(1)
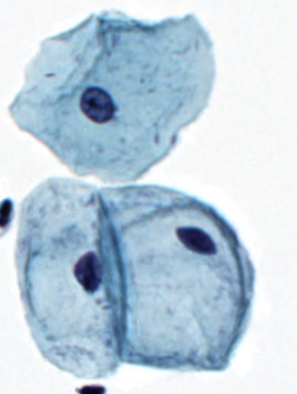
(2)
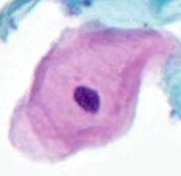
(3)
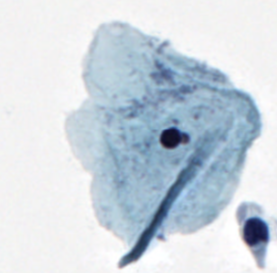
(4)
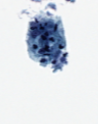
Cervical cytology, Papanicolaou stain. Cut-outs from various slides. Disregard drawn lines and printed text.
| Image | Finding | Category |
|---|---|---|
| 1 | intermediate squamous cell(s) | normal cellular component |
| 2 | superficial squamous cell(s) | normal cellular component |
| 3 | superficial squamous cell(s) | normal cellular component |
| 4 | neutrophil(s) | - |